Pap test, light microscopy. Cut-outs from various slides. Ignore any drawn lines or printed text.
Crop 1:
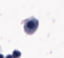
Squamous metaplasia.
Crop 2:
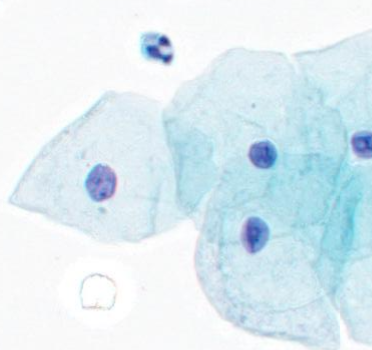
Intermediate squamous cell(s). Category: normal cellular component.
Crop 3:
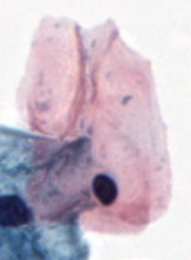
Seen here: superficial squamous cell(s) (category: normal cellular component).
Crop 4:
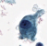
Atypical squamous cells, cannot exclude HSIL (ASC-H).
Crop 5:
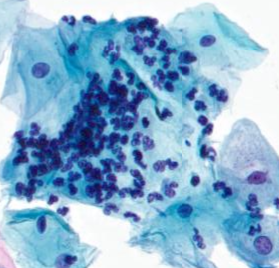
Read as neutrophil(s).